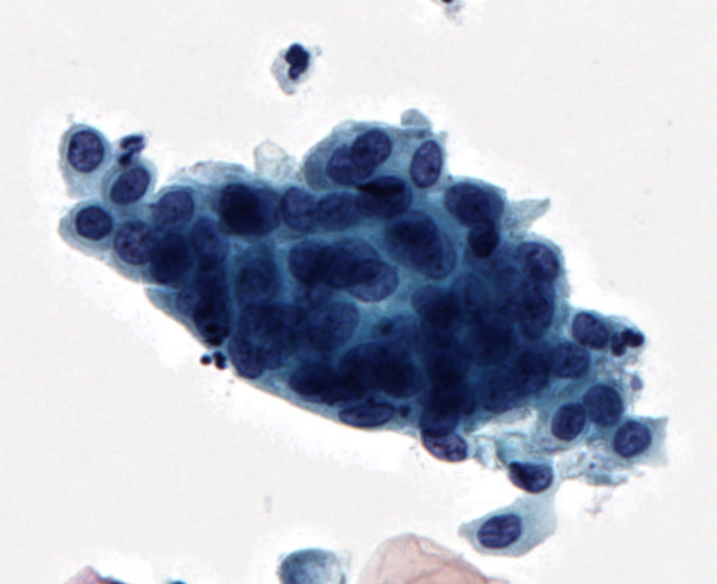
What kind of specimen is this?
Papanicolaou-stained cervical cytology.
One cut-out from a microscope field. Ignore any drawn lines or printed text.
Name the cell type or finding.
Seen here: endocervical glandular cell(s) (category: normal cellular component).